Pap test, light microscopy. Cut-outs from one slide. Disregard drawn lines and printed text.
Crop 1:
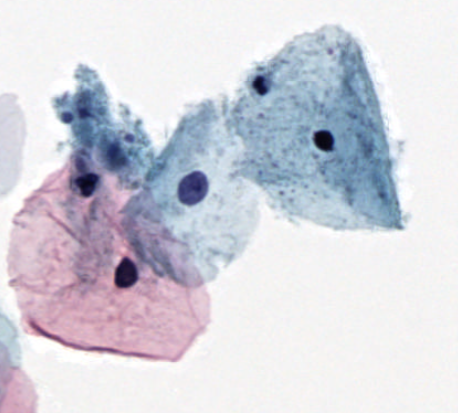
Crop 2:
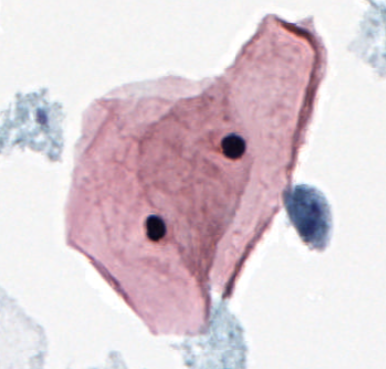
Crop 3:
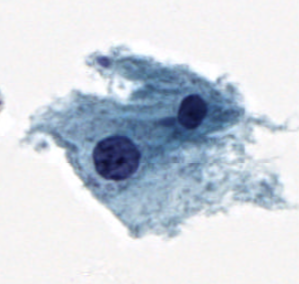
Crop 1: Gardnerella vaginalis (shift in flora suggestive of bacterial vaginosis)
Crop 2: superficial squamous cell(s)
Crop 3: Gardnerella vaginalis (shift in flora suggestive of bacterial vaginosis)